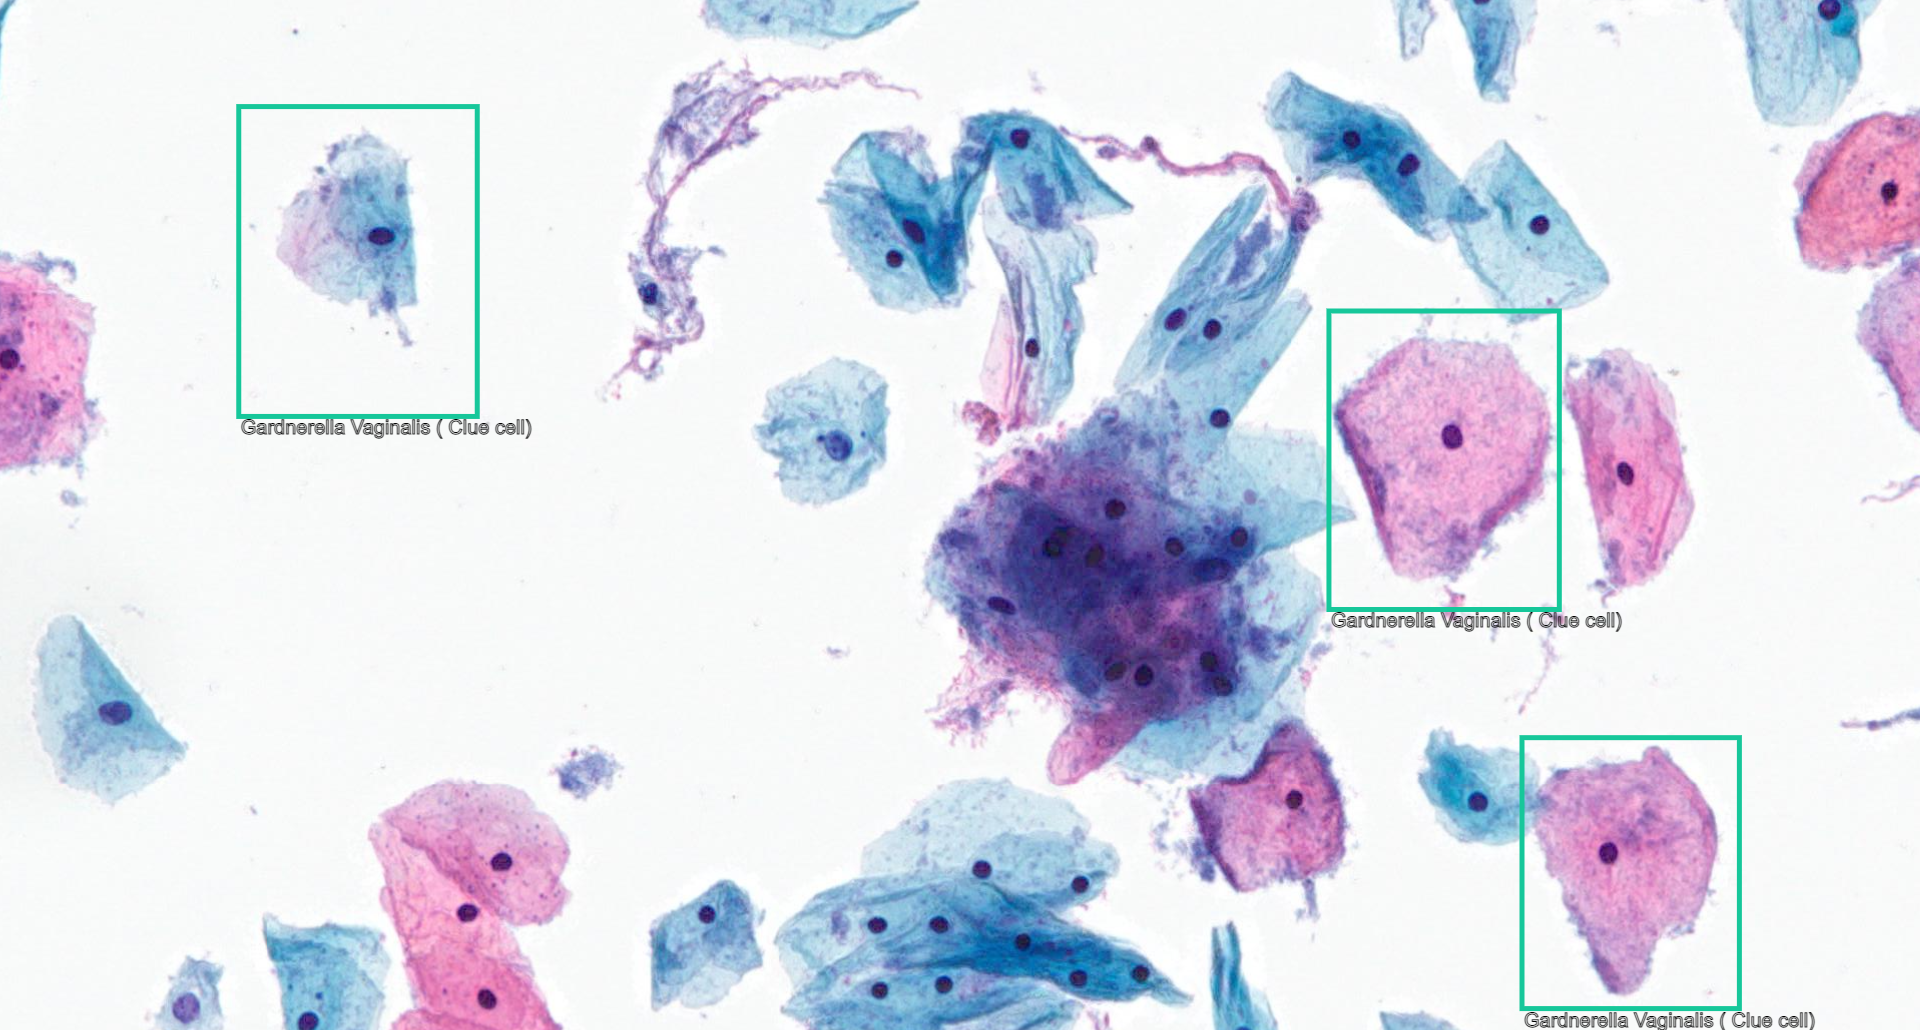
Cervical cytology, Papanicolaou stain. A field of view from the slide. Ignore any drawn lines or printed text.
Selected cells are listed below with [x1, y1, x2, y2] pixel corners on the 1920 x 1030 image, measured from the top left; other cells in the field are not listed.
- [13, 593, 223, 835]: intermediate squamous cell(s)
- [239, 107, 477, 416]: Gardnerella vaginalis (shift in flora suggestive of bacterial vaginosis)
- [724, 348, 920, 538]: intermediate squamous cell(s)
- [1329, 311, 1559, 609]: Gardnerella vaginalis (shift in flora suggestive of bacterial vaginosis)
- [1522, 738, 1739, 1009]: Gardnerella vaginalis (shift in flora suggestive of bacterial vaginosis)